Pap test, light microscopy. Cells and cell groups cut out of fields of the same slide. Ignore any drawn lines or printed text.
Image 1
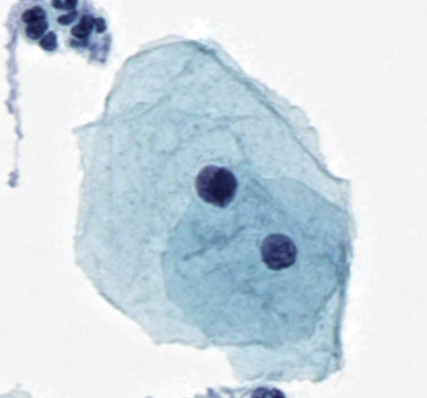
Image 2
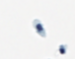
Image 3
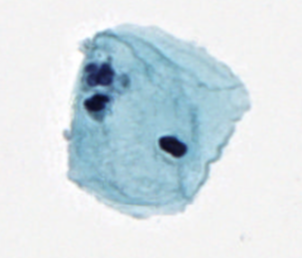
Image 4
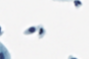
Image 1: intermediate squamous cell(s)
Image 2: endocervical cell(s)
Image 3: superficial squamous cell(s)
Image 4: endocervical cell(s)